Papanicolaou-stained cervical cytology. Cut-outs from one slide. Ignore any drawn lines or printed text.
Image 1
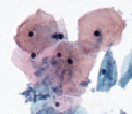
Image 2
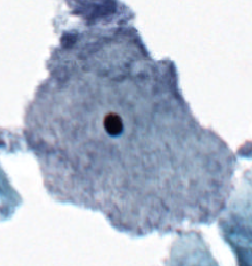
Image 1: superficial squamous cell(s)
Image 2: Gardnerella vaginalis (shift in flora suggestive of bacterial vaginosis)